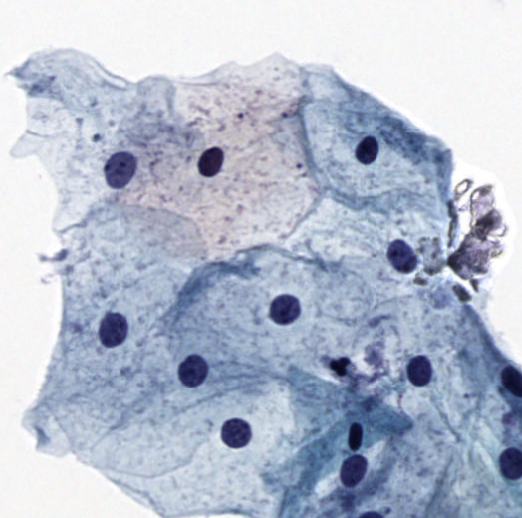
Pap test, light microscopy.
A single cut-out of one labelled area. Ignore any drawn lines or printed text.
Finding: intermediate squamous cell(s)
Category: normal cellular component